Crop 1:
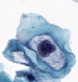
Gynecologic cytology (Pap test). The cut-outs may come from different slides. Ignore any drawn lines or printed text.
{"finding": "LSIL", "category": "epithelial cell abnormality, squamous"}
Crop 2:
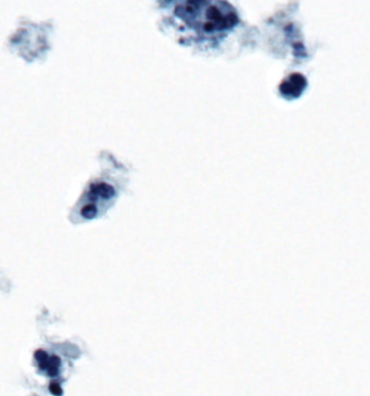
{"finding": "neutrophil(s)"}
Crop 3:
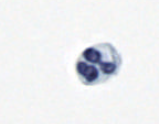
{"finding": "neutrophil(s)"}
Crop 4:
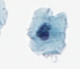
{"finding": "intermediate squamous cell(s)", "category": "normal cellular component"}
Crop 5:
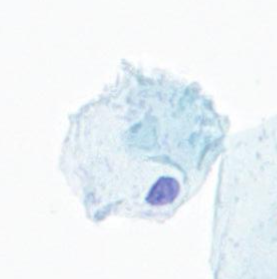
{"finding": "intermediate squamous cell(s)", "category": "normal cellular component"}